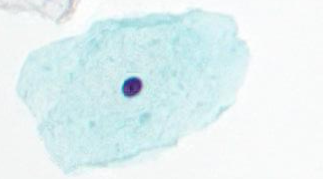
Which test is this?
Cervical Pap test under the microscope.
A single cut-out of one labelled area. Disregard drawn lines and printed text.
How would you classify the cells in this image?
Superficial squamous cell(s). Category: normal cellular component.